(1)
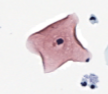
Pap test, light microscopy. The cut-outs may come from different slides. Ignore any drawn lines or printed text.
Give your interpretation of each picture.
Read as superficial squamous cell(s).
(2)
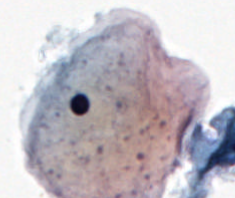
Read as superficial squamous cell(s).
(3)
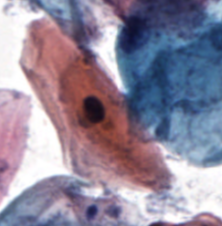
Read as superficial squamous cell(s).